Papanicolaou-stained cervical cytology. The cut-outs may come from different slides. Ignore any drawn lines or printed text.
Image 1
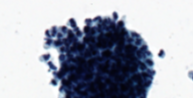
This shows polymorphonuclear neutrophil(s).
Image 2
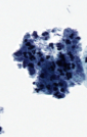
The finding here is polymorphonuclear neutrophil(s).
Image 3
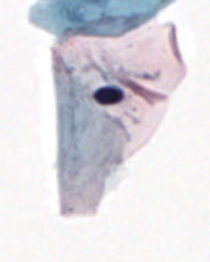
Seen here: superficial squamous cell(s) (category: normal cellular component).
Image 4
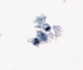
Read as Trichomonas vaginalis.
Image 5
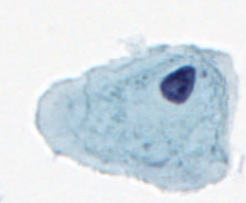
Seen here: intermediate squamous cell(s) (category: normal cellular component).